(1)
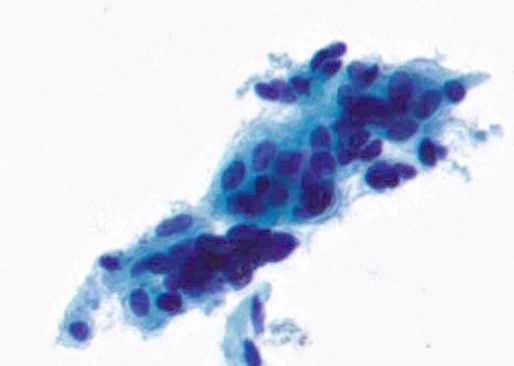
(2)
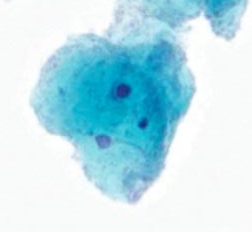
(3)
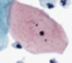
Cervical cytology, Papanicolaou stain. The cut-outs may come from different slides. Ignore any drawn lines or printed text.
Image 1: parabasal cell(s)
Image 2: Trichomonas vaginalis
Image 3: superficial squamous cell(s)